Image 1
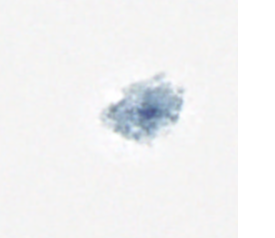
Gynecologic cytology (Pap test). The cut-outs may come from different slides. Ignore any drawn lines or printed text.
Seen here: Trichomonas vaginalis (category: organism).
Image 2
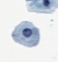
Read as parabasal cell(s).
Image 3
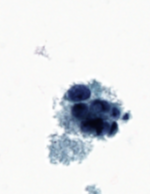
Atypical endocervical cells, NOS. Category: epithelial cell abnormality, glandular.
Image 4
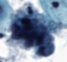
Seen here: endocervical glandular cell(s) (category: normal cellular component).